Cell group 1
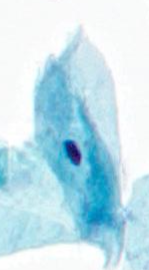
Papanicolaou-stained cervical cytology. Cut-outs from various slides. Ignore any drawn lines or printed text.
{"finding": "intermediate squamous cell(s)", "category": "normal cellular component"}
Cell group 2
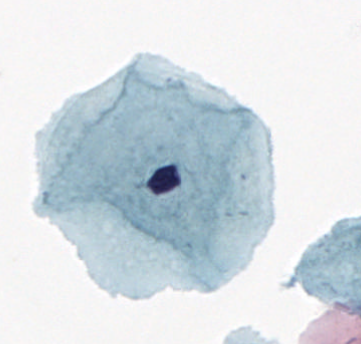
{"finding": "superficial squamous cell(s)", "category": "normal cellular component"}